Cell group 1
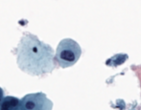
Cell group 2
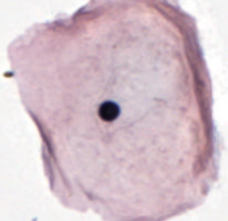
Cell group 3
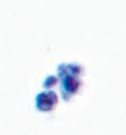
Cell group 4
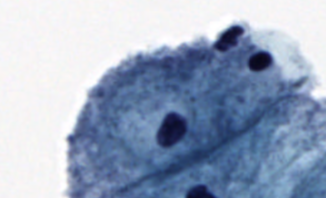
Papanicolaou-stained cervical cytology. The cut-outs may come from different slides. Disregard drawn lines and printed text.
Cell group 1: atypical squamous cells of undetermined significance (ASC-US)
Cell group 2: superficial squamous cell(s)
Cell group 3: polymorphonuclear neutrophil(s)
Cell group 4: Gardnerella vaginalis